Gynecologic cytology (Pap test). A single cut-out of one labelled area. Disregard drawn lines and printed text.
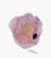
Seen here: superficial squamous cell(s) (category: normal cellular component).